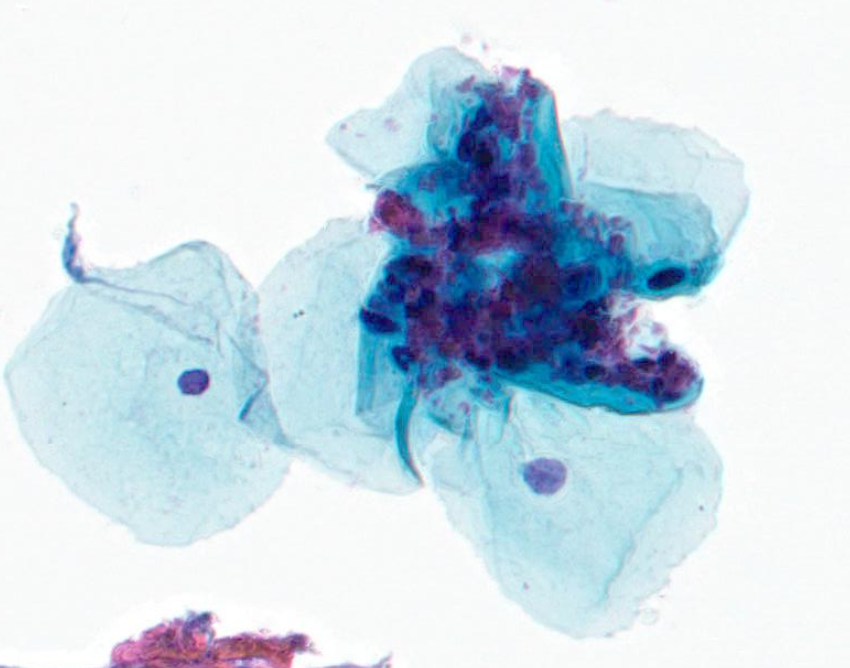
Cervical Pap test under the microscope.
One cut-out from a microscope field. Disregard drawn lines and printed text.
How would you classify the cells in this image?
The finding here is superficial squamous cell(s).